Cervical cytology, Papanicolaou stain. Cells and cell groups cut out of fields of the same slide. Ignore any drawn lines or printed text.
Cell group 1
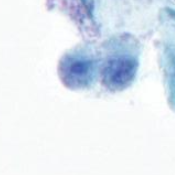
Interpretation: Trichomonas vaginalis.
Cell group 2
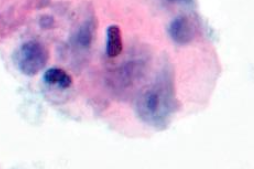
This shows Trichomonas vaginalis.
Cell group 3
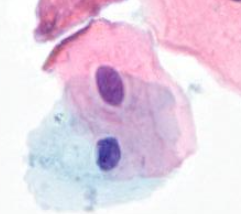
ASC-US. Category: epithelial cell abnormality, squamous.
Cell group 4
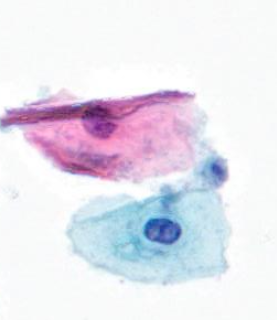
Intermediate squamous cell(s). Category: normal cellular component.
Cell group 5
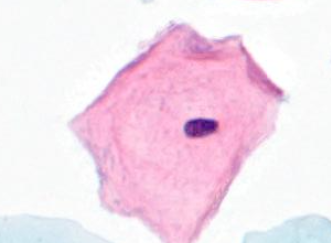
Seen here: superficial squamous cell(s) (category: normal cellular component).